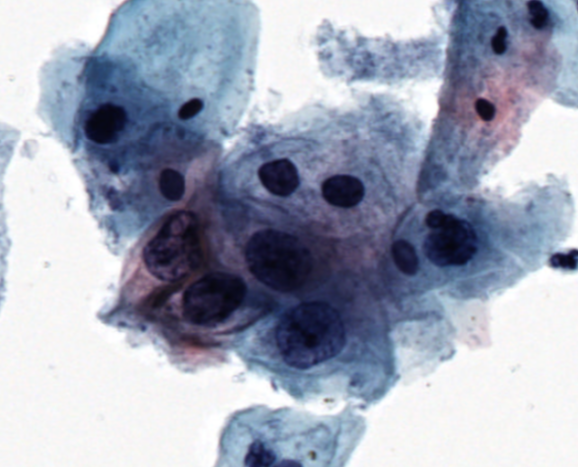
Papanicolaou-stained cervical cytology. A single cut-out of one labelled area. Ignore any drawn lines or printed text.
Interpretation: LSIL.